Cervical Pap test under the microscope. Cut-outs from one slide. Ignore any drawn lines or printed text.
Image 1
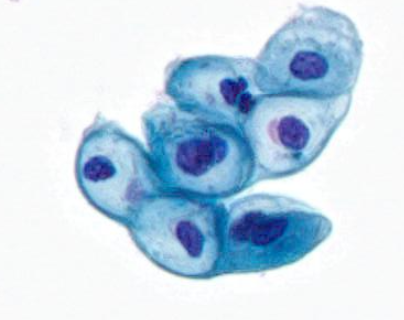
Seen here: LSIL (category: epithelial cell abnormality, squamous).
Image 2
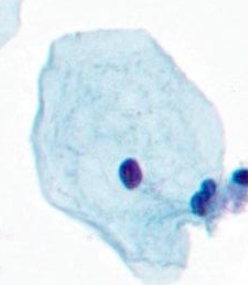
Read as superficial squamous cell(s).
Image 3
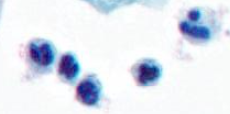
The finding here is neutrophil(s).
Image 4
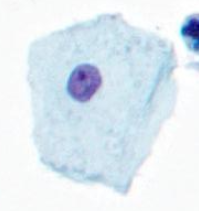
This shows intermediate squamous cell(s).
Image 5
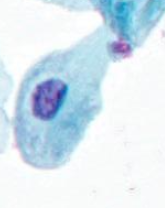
Squamous metaplasia.